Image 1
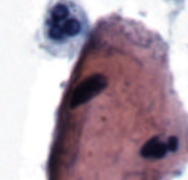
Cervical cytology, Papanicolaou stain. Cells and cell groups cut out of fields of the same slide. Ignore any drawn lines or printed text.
Superficial squamous cell(s). Category: normal cellular component.
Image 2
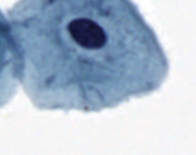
Interpretation: superficial squamous cell(s).
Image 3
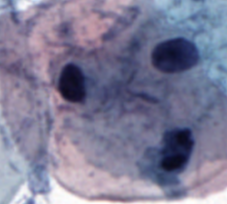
Read as superficial squamous cell(s).
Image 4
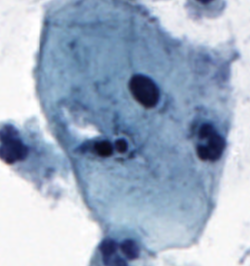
The finding here is superficial squamous cell(s).
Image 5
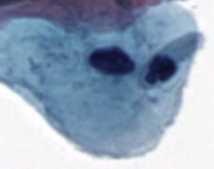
Interpretation: superficial squamous cell(s).
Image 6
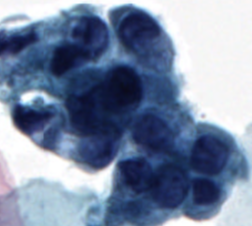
Read as endocervical glandular cell(s).
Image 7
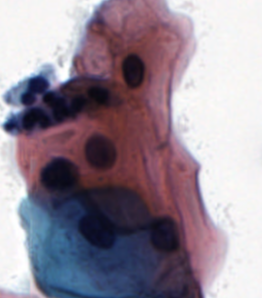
Superficial squamous cell(s).
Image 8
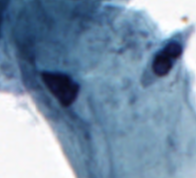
This shows superficial squamous cell(s).